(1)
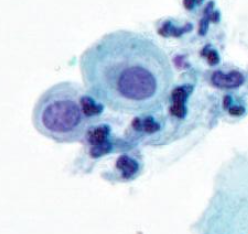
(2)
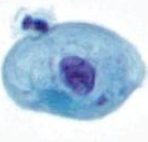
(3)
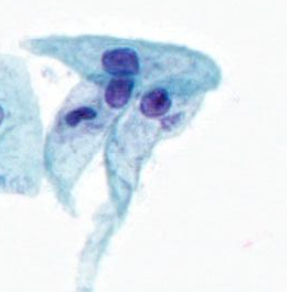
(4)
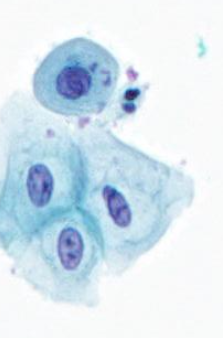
Gynecologic cytology (Pap test).
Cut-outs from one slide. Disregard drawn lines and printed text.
Image 1: ASC-H
Image 2: squamous metaplasia
Image 3: LSIL
Image 4: ASC-US